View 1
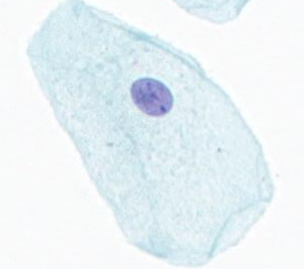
Papanicolaou-stained cervical cytology.
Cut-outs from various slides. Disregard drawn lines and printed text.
Intermediate squamous cell(s).
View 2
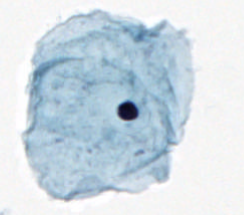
Read as superficial squamous cell(s).
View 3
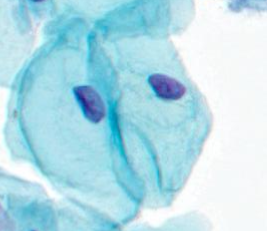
Intermediate squamous cell(s). Category: normal cellular component.
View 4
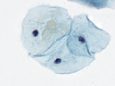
Superficial squamous cell(s). Category: normal cellular component.
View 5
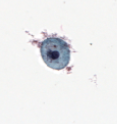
Interpretation: squamous metaplasia.
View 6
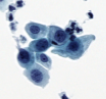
Squamous metaplasia.
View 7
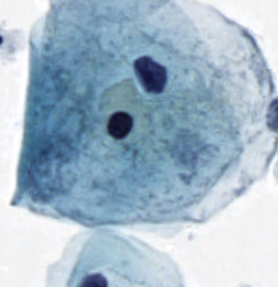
The finding here is intermediate squamous cell(s).
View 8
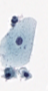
The finding here is intermediate squamous cell(s).